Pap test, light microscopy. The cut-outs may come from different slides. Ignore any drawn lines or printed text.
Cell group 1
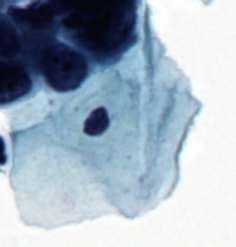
Seen here: intermediate squamous cell(s) (category: normal cellular component).
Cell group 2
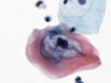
Low-grade squamous intraepithelial lesion (LSIL). Category: epithelial cell abnormality, squamous.
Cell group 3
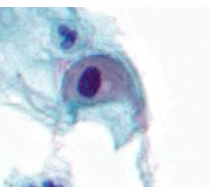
Read as squamous cell carcinoma (SCC).
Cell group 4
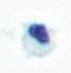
Interpretation: neutrophil(s).
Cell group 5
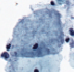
Gardnerella vaginalis. Category: organism.